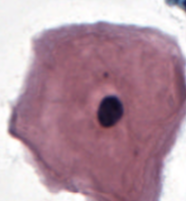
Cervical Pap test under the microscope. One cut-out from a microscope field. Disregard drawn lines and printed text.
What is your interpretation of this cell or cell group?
Seen here: superficial squamous cell(s) (category: normal cellular component).